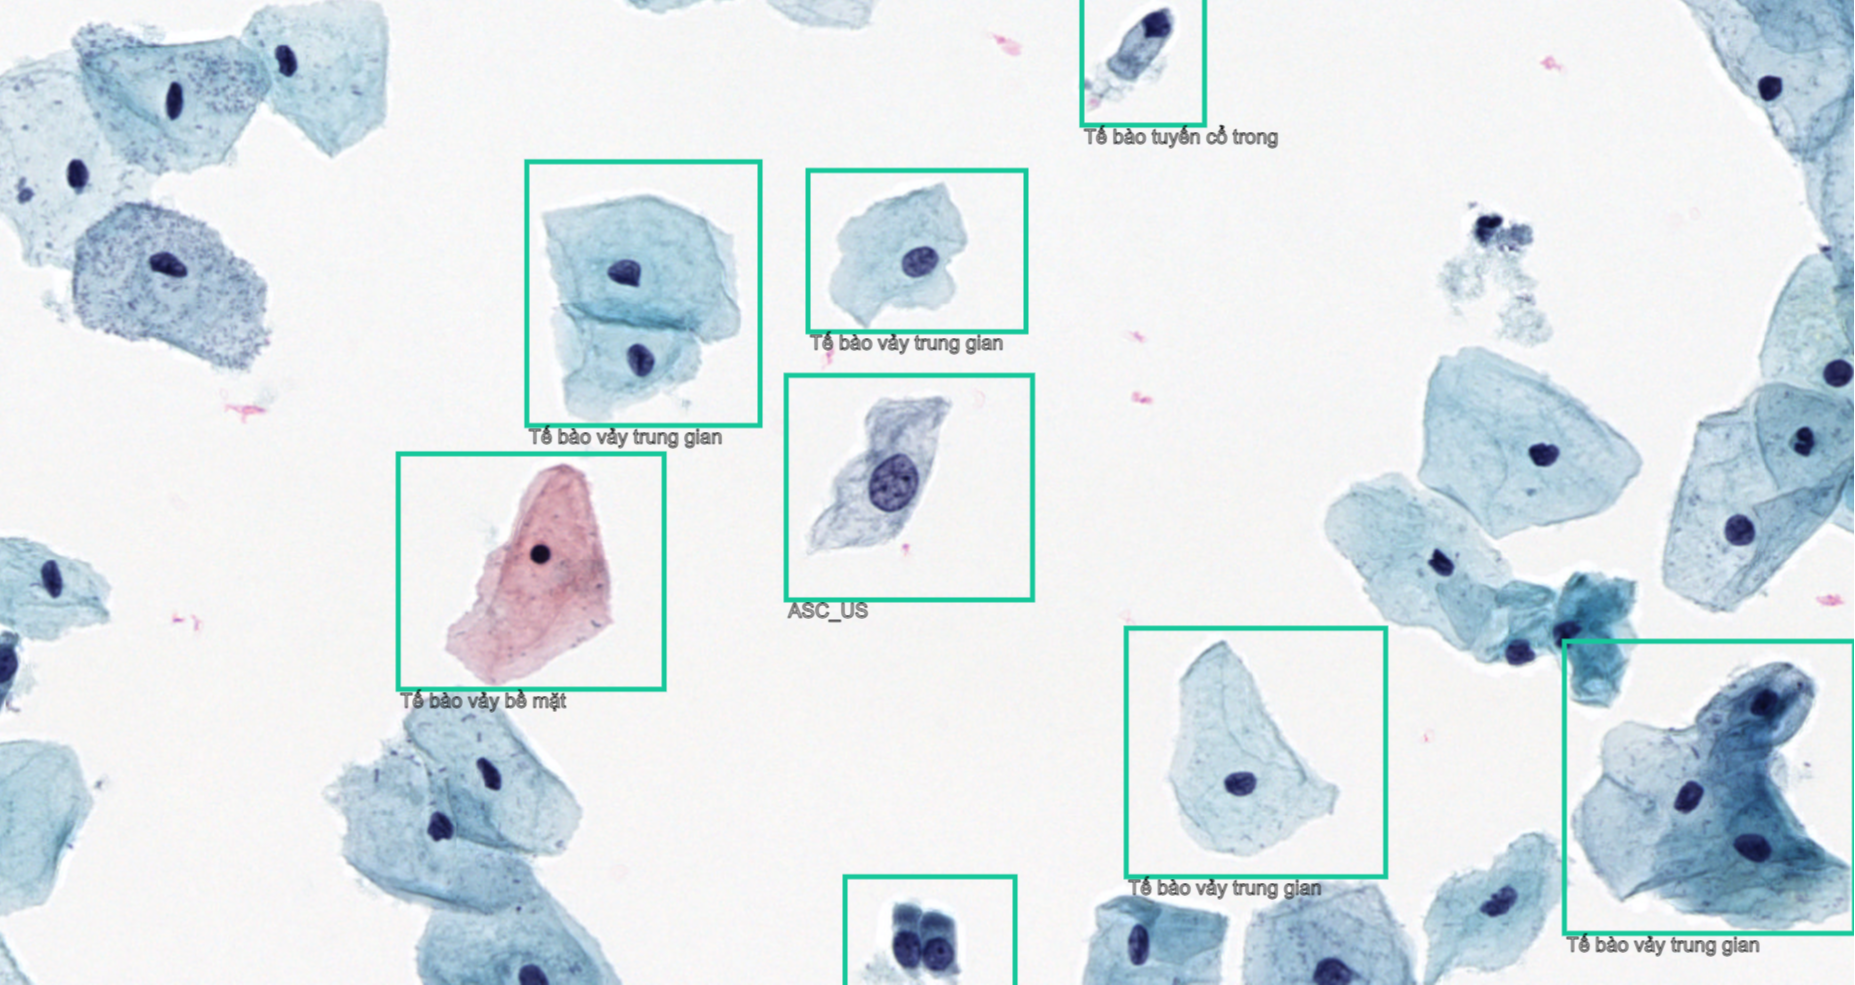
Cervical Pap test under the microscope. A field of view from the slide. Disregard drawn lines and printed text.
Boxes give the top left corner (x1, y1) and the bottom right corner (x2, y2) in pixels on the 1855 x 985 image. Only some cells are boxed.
Intermediate squamous cell(s) at x1=0, y1=0, x2=447, y2=347
Superficial squamous cell(s) at x1=399, y1=454, x2=665, y2=690
Intermediate squamous cell(s) at x1=527, y1=162, x2=761, y2=426
Atypical squamous cells of undetermined significance (ASC-US) at x1=787, y1=376, x2=1033, y2=600
Intermediate squamous cell(s) at x1=809, y1=171, x2=1027, y2=332
Endocervical cell(s) at x1=846, y1=877, x2=1016, y2=985
Endocervical cell(s) at x1=1082, y1=0, x2=1205, y2=126
Intermediate squamous cell(s) at x1=1127, y1=629, x2=1386, y2=877
Superficial squamous cell(s) at x1=1315, y1=351, x2=1654, y2=658
Intermediate squamous cell(s) at x1=1565, y1=642, x2=1855, y2=934